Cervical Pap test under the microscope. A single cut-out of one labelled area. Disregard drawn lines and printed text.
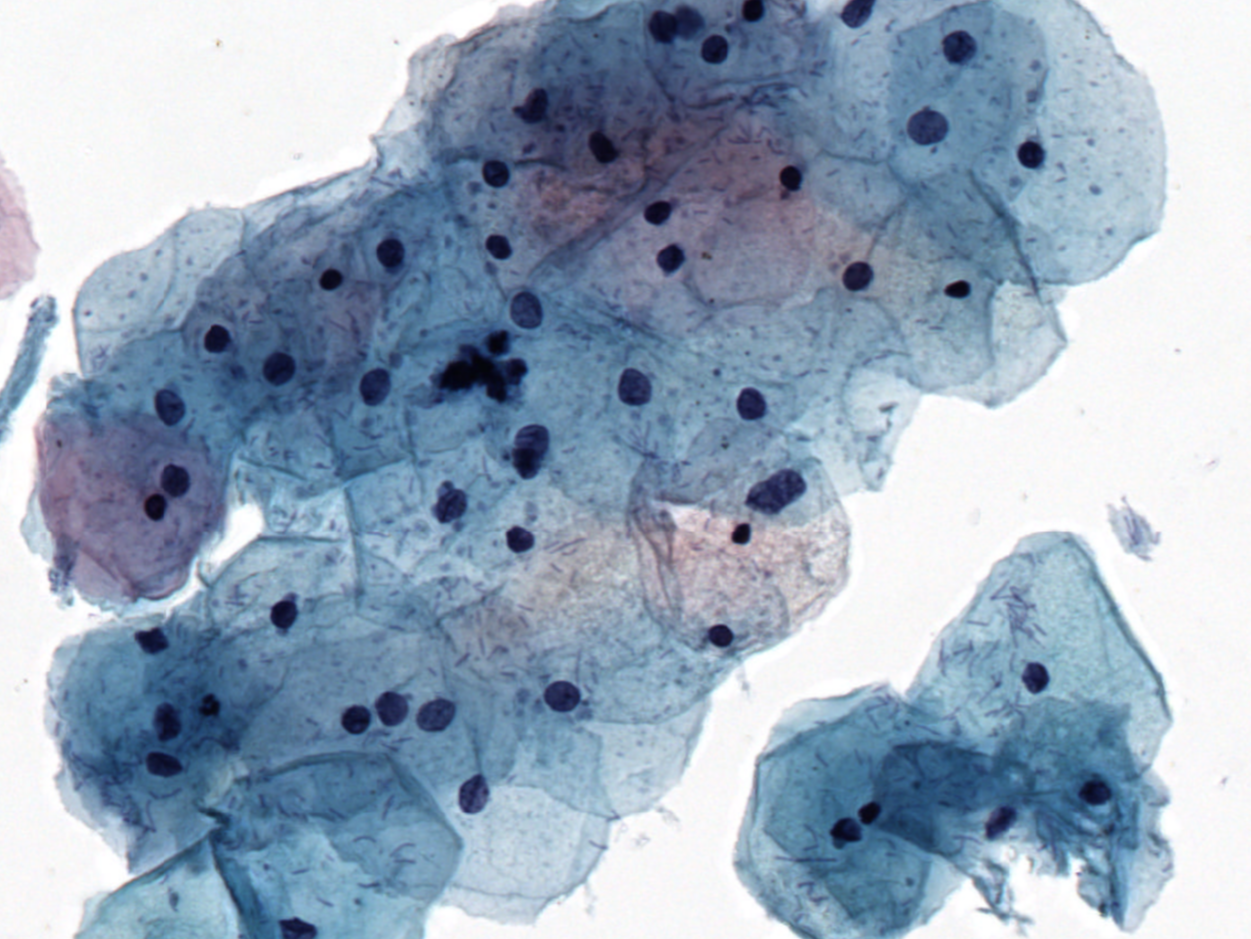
Intermediate squamous cell(s). Category: normal cellular component.